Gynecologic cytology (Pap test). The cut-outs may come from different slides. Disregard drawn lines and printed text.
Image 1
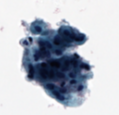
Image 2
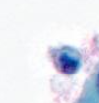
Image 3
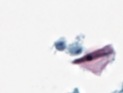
{"image_1": "parabasal cell(s)", "image_2": "neutrophil(s)", "image_3": "Trichomonas vaginalis"}